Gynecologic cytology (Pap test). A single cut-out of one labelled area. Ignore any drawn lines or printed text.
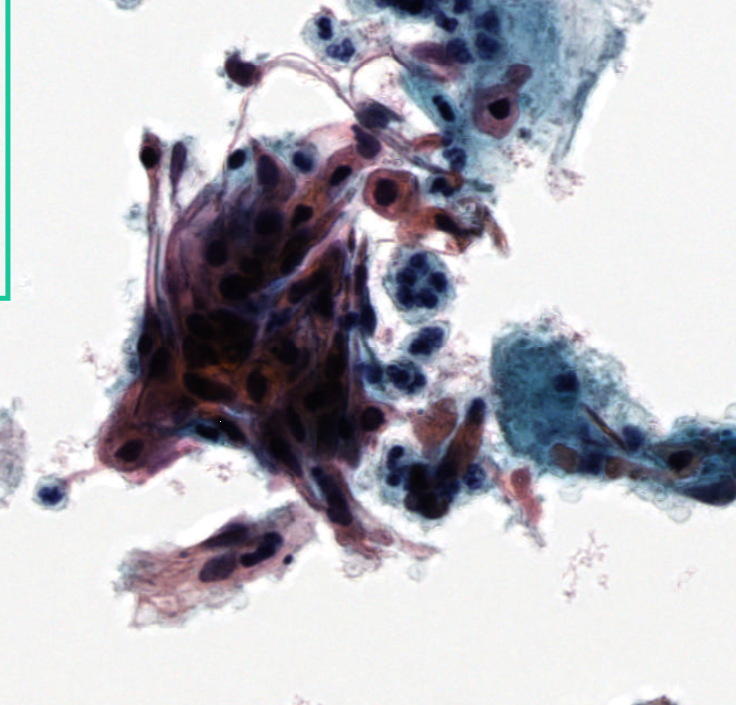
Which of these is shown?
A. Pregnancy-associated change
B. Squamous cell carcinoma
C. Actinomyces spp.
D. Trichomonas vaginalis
B. Squamous cell carcinoma